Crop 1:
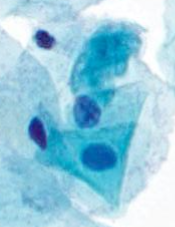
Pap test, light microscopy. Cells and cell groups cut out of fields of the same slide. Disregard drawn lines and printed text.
Finding: squamous metaplasia
Category: non-neoplastic finding
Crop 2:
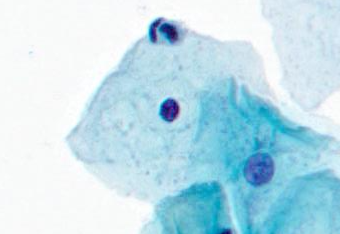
Finding: intermediate squamous cell(s)
Category: normal cellular component
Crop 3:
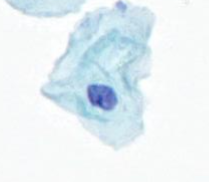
Finding: intermediate squamous cell(s)
Category: normal cellular component
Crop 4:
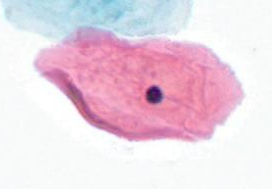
Finding: superficial squamous cell(s)
Category: normal cellular component
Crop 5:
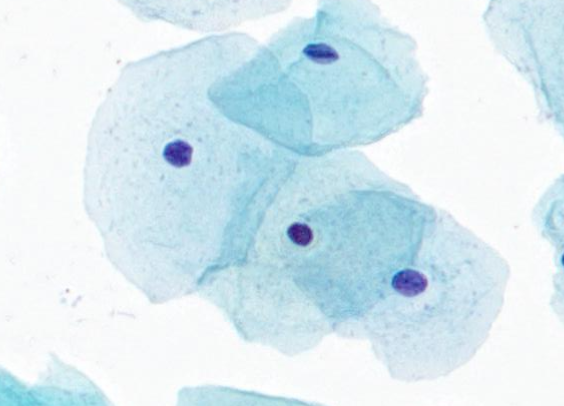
Finding: intermediate squamous cell(s)
Category: normal cellular component